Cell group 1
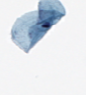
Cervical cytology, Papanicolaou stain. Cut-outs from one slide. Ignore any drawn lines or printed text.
Intermediate squamous cell(s). Category: normal cellular component.
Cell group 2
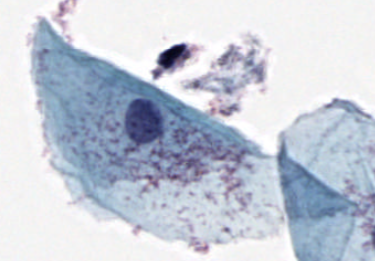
This shows intermediate squamous cell(s).
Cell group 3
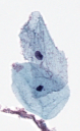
Interpretation: intermediate squamous cell(s).
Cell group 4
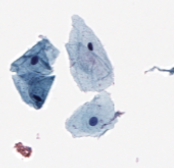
Seen here: intermediate squamous cell(s) (category: normal cellular component).